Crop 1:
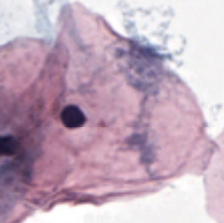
Pap test, light microscopy.
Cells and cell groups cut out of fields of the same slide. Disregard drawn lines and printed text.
Interpretation: superficial squamous cell(s).
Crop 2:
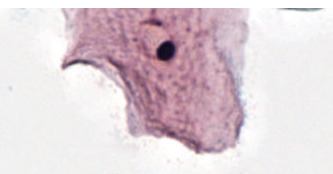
This shows superficial squamous cell(s).
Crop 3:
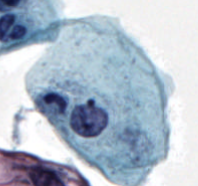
Intermediate squamous cell(s).
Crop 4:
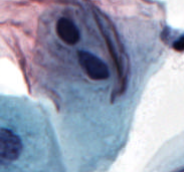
Intermediate squamous cell(s).
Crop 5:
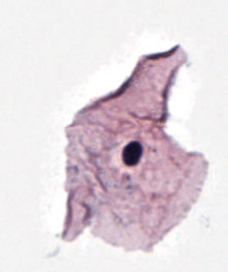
Seen here: superficial squamous cell(s) (category: normal cellular component).
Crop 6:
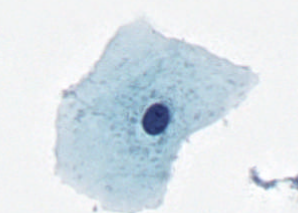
This shows intermediate squamous cell(s).
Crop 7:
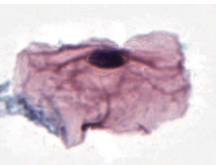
This shows superficial squamous cell(s).
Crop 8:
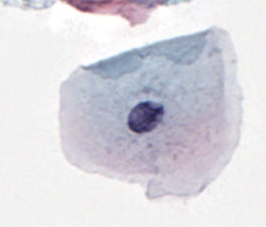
This shows superficial squamous cell(s).